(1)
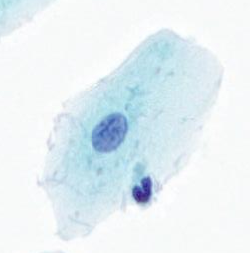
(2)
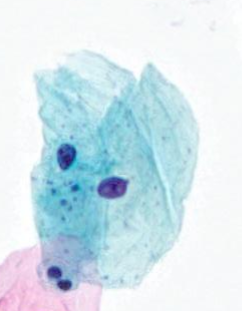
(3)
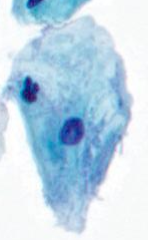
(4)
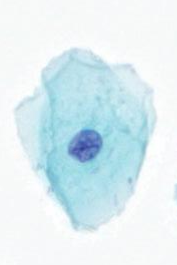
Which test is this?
Pap test, light microscopy.
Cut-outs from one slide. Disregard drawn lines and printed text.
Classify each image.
Image 1: intermediate squamous cell(s)
Image 2: intermediate squamous cell(s)
Image 3: intermediate squamous cell(s)
Image 4: intermediate squamous cell(s)